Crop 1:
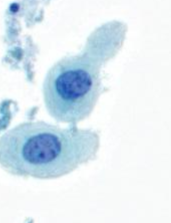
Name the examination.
Papanicolaou-stained cervical cytology.
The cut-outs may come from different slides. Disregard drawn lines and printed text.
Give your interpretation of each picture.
The finding here is squamous metaplasia.
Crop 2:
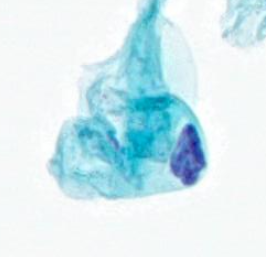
Low-grade squamous intraepithelial lesion (LSIL). Category: epithelial cell abnormality, squamous.
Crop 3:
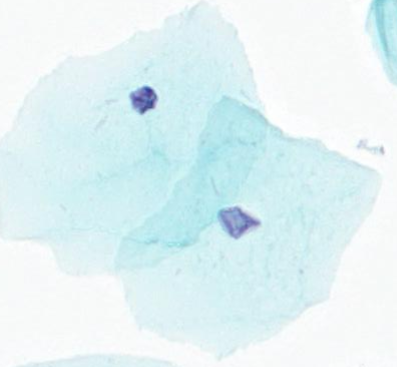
This shows intermediate squamous cell(s).